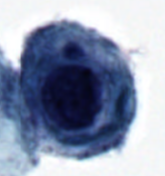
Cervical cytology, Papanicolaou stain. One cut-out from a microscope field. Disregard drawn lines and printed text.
Seen here: ASC-H (category: epithelial cell abnormality, squamous).